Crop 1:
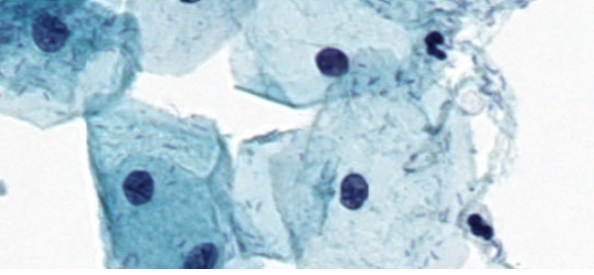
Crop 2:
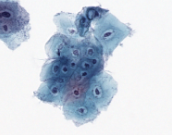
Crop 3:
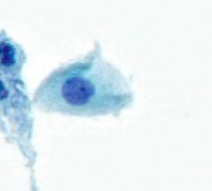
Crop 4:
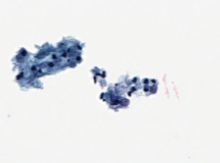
Papanicolaou-stained cervical cytology.
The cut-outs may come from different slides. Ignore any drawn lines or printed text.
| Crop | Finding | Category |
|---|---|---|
| 1 | intermediate squamous cell(s) | normal cellular component |
| 2 | squamous cell(s) with a perinuclear halo | - |
| 3 | squamous metaplasia | non-neoplastic finding |
| 4 | polymorphonuclear neutrophil(s) | - |